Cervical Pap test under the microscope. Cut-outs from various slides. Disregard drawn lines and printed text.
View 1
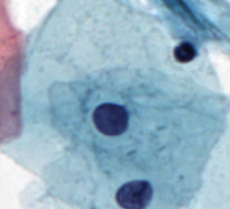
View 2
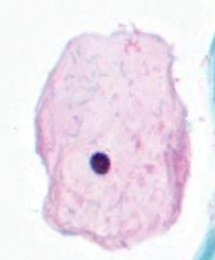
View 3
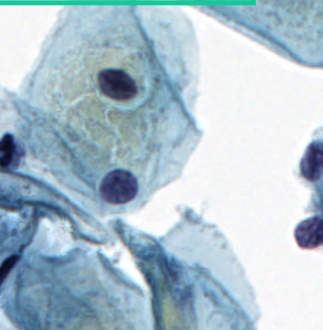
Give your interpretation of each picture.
View 1: intermediate squamous cell(s)
View 2: superficial squamous cell(s)
View 3: intermediate squamous cell(s)